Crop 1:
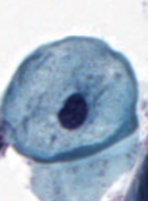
Cervical Pap test under the microscope.
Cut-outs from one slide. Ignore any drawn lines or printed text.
Interpretation: atypical squamous cells of undetermined significance (ASC-US).
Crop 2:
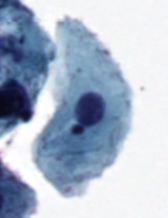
This shows squamous metaplasia.
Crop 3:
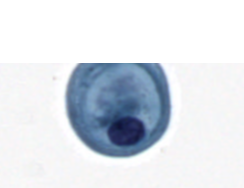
Seen here: squamous metaplasia (category: non-neoplastic finding).
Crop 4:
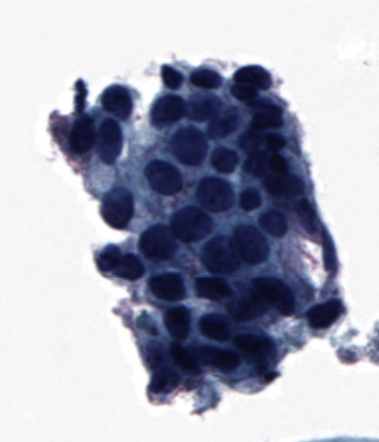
This shows atypical squamous cells, cannot exclude HSIL (ASC-H).
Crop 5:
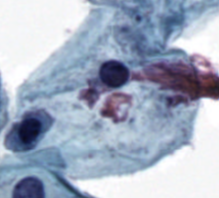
This shows intermediate squamous cell(s).